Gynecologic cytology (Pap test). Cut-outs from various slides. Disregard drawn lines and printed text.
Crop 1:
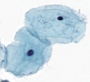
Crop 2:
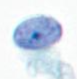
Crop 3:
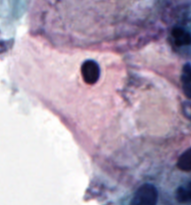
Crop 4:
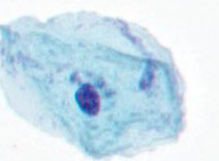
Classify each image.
Crop 1: superficial squamous cell(s)
Crop 2: Trichomonas vaginalis
Crop 3: superficial squamous cell(s)
Crop 4: intermediate squamous cell(s)